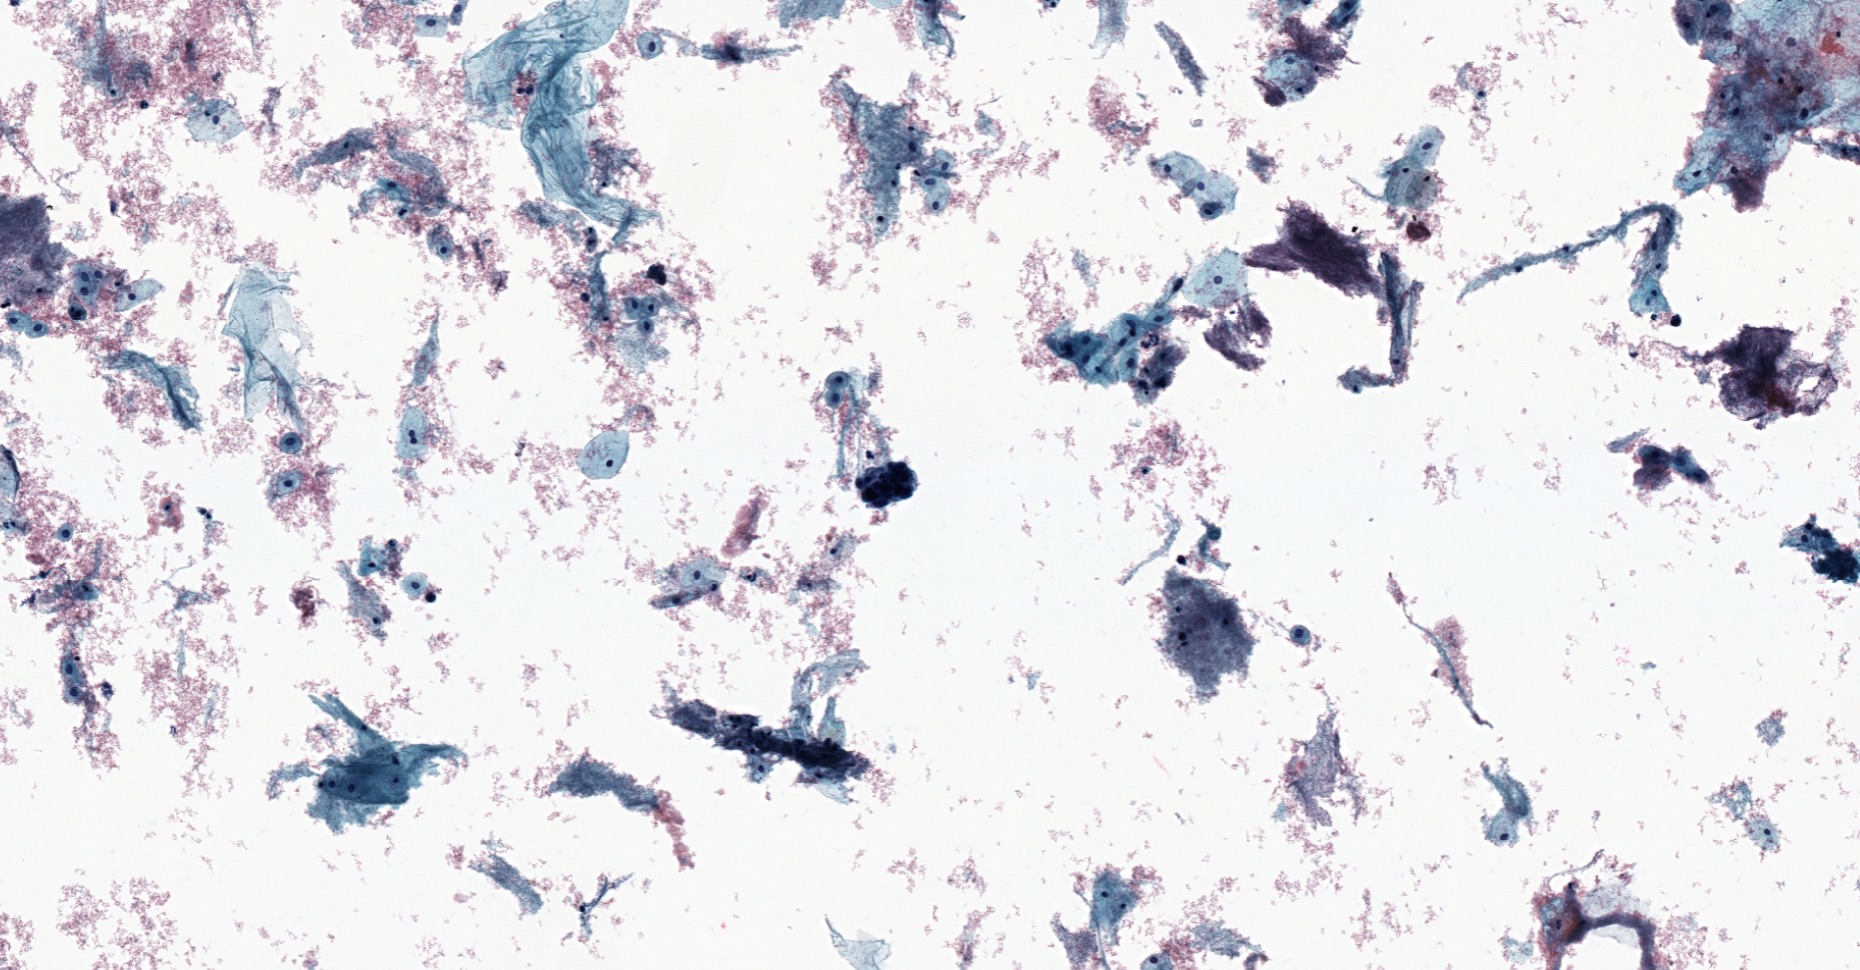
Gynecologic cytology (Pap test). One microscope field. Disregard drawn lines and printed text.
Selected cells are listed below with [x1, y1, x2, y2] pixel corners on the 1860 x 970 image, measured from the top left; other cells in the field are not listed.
Squamous metaplasia at [5, 305, 50, 349]
Squamous metaplasia at [45, 512, 88, 547]
Squamous metaplasia at [57, 649, 98, 727]
Squamous metaplasia at [64, 254, 129, 314]
Squamous metaplasia at [268, 429, 332, 507]
Squamous metaplasia at [397, 570, 445, 610]
Squamous metaplasia at [403, 0, 491, 46]
Squamous metaplasia at [433, 224, 483, 269]
Squamous metaplasia at [571, 217, 611, 261]
Squamous metaplasia at [614, 282, 676, 352]
Squamous metaplasia at [825, 366, 862, 410]
Squamous metaplasia at [911, 142, 976, 233]
Squamous metaplasia at [1044, 290, 1176, 388]
Squamous metaplasia at [1189, 194, 1243, 231]
Squamous metaplasia at [1281, 609, 1324, 663]
Squamous metaplasia at [1646, 434, 1721, 500]